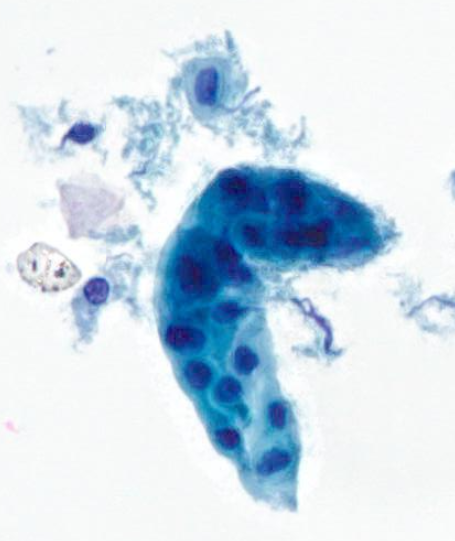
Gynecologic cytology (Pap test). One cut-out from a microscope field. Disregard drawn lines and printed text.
Seen here: parabasal cell(s) (category: normal cellular component).